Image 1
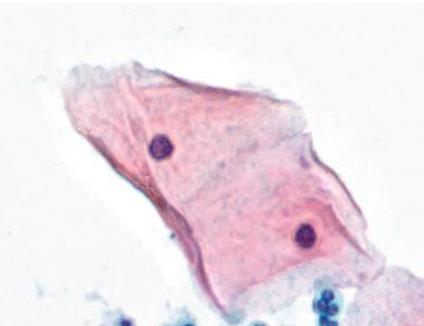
Pap test, light microscopy.
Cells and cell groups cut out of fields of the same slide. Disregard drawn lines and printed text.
Interpretation: superficial squamous cell(s).
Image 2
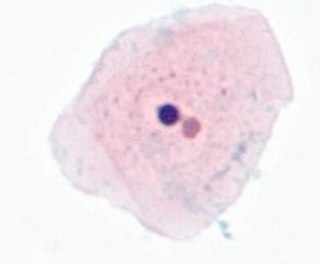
This shows superficial squamous cell(s).
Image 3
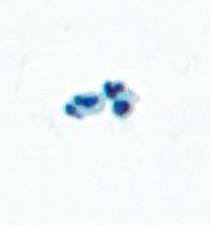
The finding here is polymorphonuclear neutrophil(s).